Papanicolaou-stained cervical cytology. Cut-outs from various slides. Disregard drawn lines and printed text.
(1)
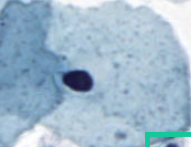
{"finding": "superficial squamous cell(s)", "category": "normal cellular component"}
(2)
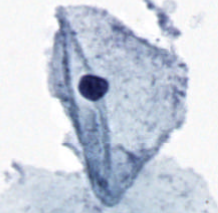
{"finding": "Gardnerella vaginalis", "category": "organism"}